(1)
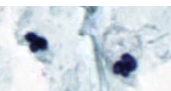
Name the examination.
Cervical Pap test under the microscope.
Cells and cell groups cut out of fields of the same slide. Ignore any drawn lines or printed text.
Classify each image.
The finding here is neutrophil(s).
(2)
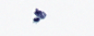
The finding here is neutrophil(s).
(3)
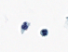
Neutrophil(s).
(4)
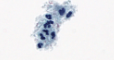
This shows neutrophil(s).
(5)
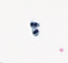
Read as neutrophil(s).